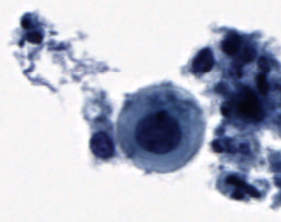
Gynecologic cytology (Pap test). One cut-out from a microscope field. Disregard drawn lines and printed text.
The finding here is parabasal cell(s).